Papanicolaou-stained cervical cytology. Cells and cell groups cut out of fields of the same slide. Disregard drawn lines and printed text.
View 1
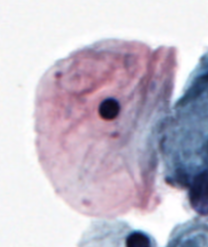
Seen here: superficial squamous cell(s) (category: normal cellular component).
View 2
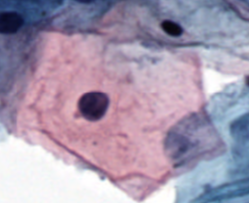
Seen here: superficial squamous cell(s) (category: normal cellular component).